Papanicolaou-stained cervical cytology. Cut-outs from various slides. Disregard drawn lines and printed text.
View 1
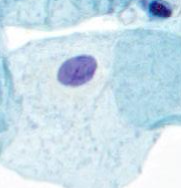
Finding: intermediate squamous cell(s)
Category: normal cellular component
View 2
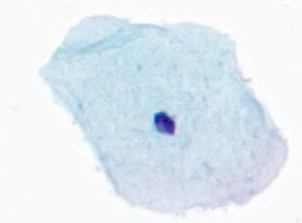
Finding: superficial squamous cell(s)
Category: normal cellular component
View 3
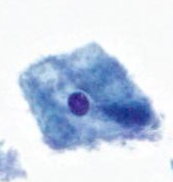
Finding: shift in flora suggestive of bacterial vaginosis
Category: organism
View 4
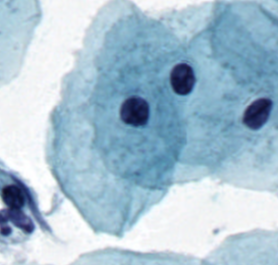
Finding: intermediate squamous cell(s)
Category: normal cellular component